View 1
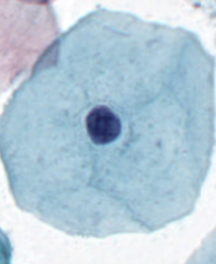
Gynecologic cytology (Pap test).
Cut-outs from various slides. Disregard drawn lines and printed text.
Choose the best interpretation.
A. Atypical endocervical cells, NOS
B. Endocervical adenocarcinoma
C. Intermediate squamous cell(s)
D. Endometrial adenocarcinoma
C. Intermediate squamous cell(s)
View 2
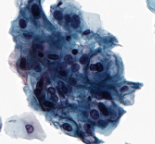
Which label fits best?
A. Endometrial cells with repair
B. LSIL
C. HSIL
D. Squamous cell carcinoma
B. LSIL
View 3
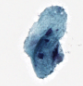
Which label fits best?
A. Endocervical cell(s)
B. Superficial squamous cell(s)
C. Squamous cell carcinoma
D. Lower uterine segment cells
B. Superficial squamous cell(s)